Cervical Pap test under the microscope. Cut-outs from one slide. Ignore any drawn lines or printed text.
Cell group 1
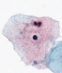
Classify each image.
The finding here is superficial squamous cell(s).
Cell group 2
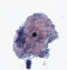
Read as shift in flora suggestive of bacterial vaginosis.
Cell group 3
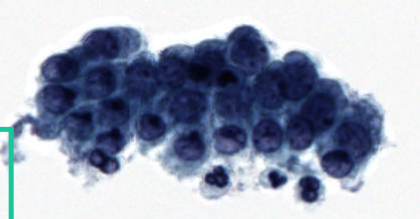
Endocervical cell(s). Category: normal cellular component.
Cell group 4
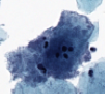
Read as shift in flora suggestive of bacterial vaginosis.
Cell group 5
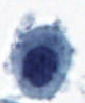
ASC-H.
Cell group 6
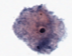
Read as shift in flora suggestive of bacterial vaginosis.